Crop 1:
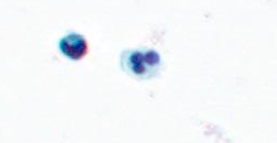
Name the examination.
Gynecologic cytology (Pap test).
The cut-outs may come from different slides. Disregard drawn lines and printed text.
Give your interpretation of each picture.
Read as polymorphonuclear neutrophil(s).
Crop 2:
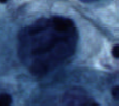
HSIL.